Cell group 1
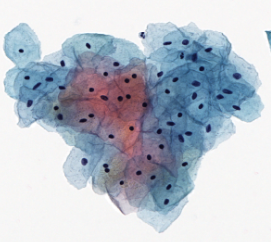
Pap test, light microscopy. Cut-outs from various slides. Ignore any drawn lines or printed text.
{"finding": "superficial squamous cell(s)", "category": "normal cellular component"}
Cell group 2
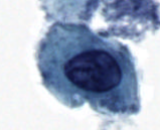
{"finding": "ASC-H", "category": "epithelial cell abnormality, squamous"}
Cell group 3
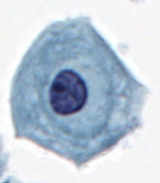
{"finding": "parabasal cell(s)", "category": "normal cellular component"}
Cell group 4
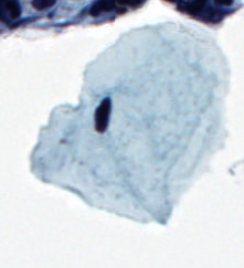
{"finding": "intermediate squamous cell(s)", "category": "normal cellular component"}